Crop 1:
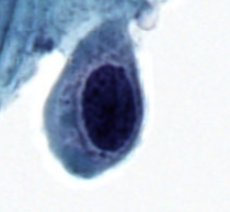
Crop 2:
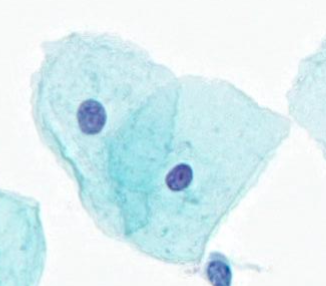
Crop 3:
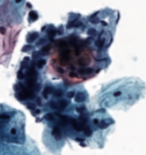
Gynecologic cytology (Pap test).
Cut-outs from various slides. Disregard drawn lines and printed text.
{"crop_1": "HSIL", "crop_2": "intermediate squamous cell(s)", "crop_3": "endocervical cell(s)"}